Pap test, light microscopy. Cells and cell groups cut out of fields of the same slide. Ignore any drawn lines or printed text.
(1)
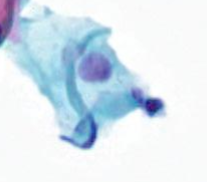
Finding: intermediate squamous cell(s)
Category: normal cellular component
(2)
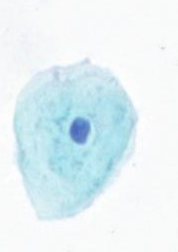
Finding: intermediate squamous cell(s)
Category: normal cellular component
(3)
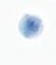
Finding: Trichomonas vaginalis
Category: organism
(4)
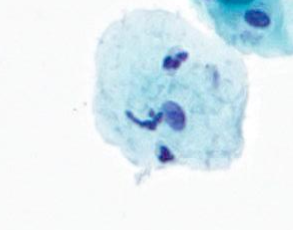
Finding: intermediate squamous cell(s)
Category: normal cellular component
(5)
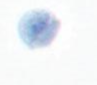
Finding: Trichomonas vaginalis
Category: organism